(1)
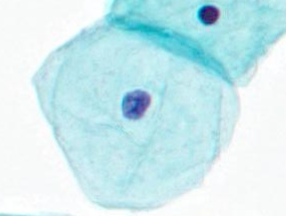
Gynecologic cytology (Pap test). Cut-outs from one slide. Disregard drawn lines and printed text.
Read as intermediate squamous cell(s).
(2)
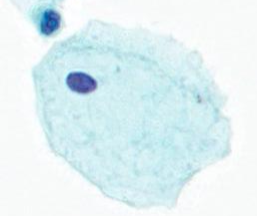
Interpretation: intermediate squamous cell(s).
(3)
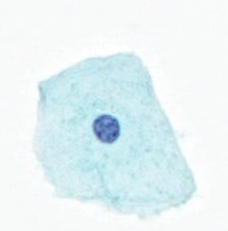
Read as intermediate squamous cell(s).
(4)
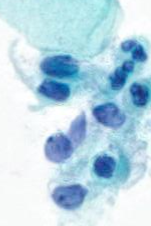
Interpretation: endocervical glandular cell(s).
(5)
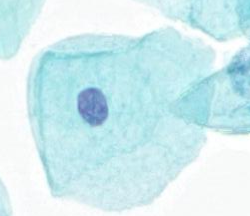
Intermediate squamous cell(s). Category: normal cellular component.
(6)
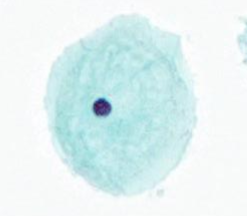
The finding here is superficial squamous cell(s).